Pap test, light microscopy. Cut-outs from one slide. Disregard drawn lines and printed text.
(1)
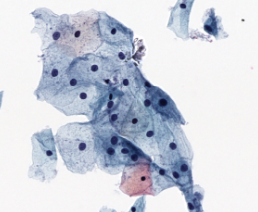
Read as superficial squamous cell(s).
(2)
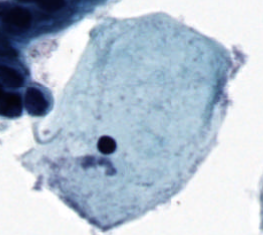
Superficial squamous cell(s). Category: normal cellular component.
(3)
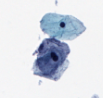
Interpretation: Gardnerella vaginalis.
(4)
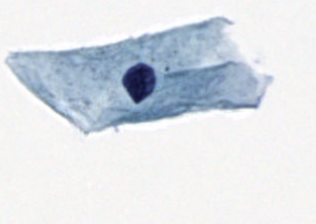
Seen here: intermediate squamous cell(s) (category: normal cellular component).
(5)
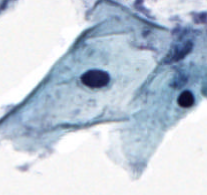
Interpretation: superficial squamous cell(s).
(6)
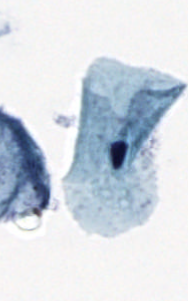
Superficial squamous cell(s). Category: normal cellular component.